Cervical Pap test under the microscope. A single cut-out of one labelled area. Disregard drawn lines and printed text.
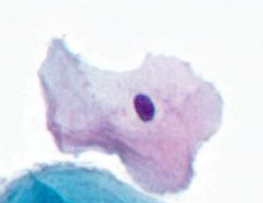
Interpretation: superficial squamous cell(s).